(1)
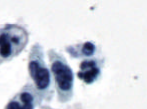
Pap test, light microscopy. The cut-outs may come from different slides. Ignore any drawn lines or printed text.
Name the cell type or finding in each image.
Read as polymorphonuclear neutrophil(s).
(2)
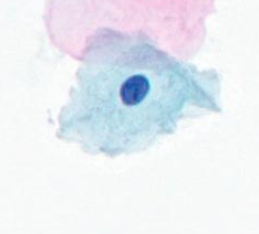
Intermediate squamous cell(s).
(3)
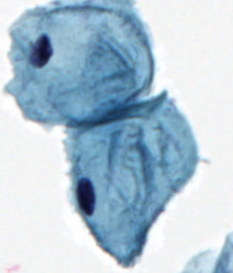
Seen here: superficial squamous cell(s) (category: normal cellular component).
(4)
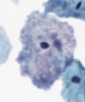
Shift in flora suggestive of bacterial vaginosis.
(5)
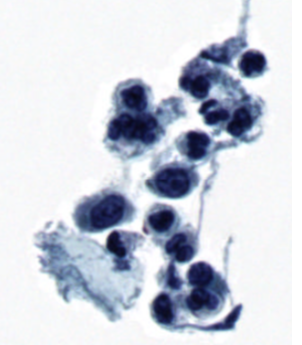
Interpretation: high-grade squamous intraepithelial lesion (HSIL).